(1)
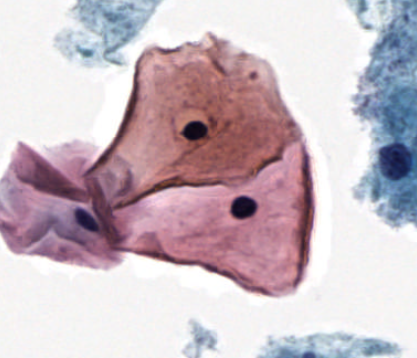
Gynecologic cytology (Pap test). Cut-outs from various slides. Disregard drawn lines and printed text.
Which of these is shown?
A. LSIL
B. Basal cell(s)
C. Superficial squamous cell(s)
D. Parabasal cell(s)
C. Superficial squamous cell(s)
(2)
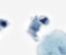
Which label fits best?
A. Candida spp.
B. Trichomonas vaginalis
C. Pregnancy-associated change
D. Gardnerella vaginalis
B. Trichomonas vaginalis